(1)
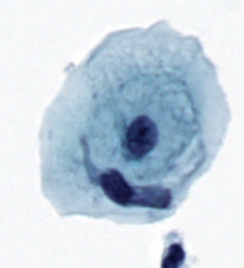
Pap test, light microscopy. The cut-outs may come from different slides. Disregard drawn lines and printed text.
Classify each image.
Read as intermediate squamous cell(s).
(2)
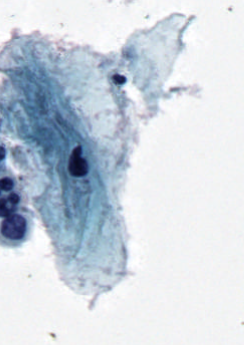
The finding here is intermediate squamous cell(s).
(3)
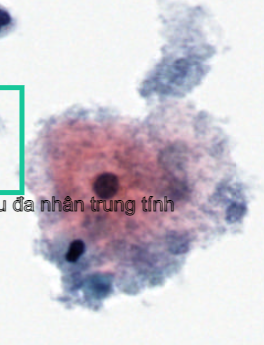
The finding here is Gardnerella vaginalis (shift in flora suggestive of bacterial vaginosis).